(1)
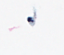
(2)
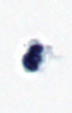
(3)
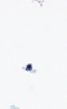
Cervical Pap test under the microscope.
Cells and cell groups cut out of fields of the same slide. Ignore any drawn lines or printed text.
Image 1: neutrophil(s)
Image 2: neutrophil(s)
Image 3: neutrophil(s)